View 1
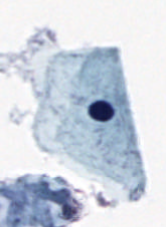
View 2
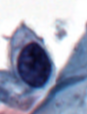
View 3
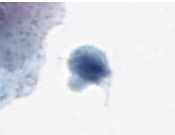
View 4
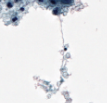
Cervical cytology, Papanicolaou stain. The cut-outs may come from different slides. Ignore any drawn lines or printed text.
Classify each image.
View 1: intermediate squamous cell(s)
View 2: high-grade squamous intraepithelial lesion (HSIL)
View 3: Trichomonas vaginalis
View 4: fungal organisms morphologically consistent with Candida spp.